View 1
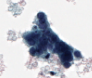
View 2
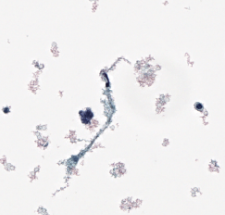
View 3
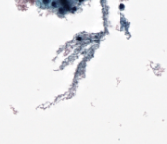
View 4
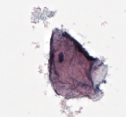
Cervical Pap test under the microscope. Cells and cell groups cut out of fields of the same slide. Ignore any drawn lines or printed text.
{"view_1": "atypical glandular cells, NOS", "view_2": "Candida spp.", "view_3": "Candida spp.", "view_4": "superficial squamous cell(s)"}